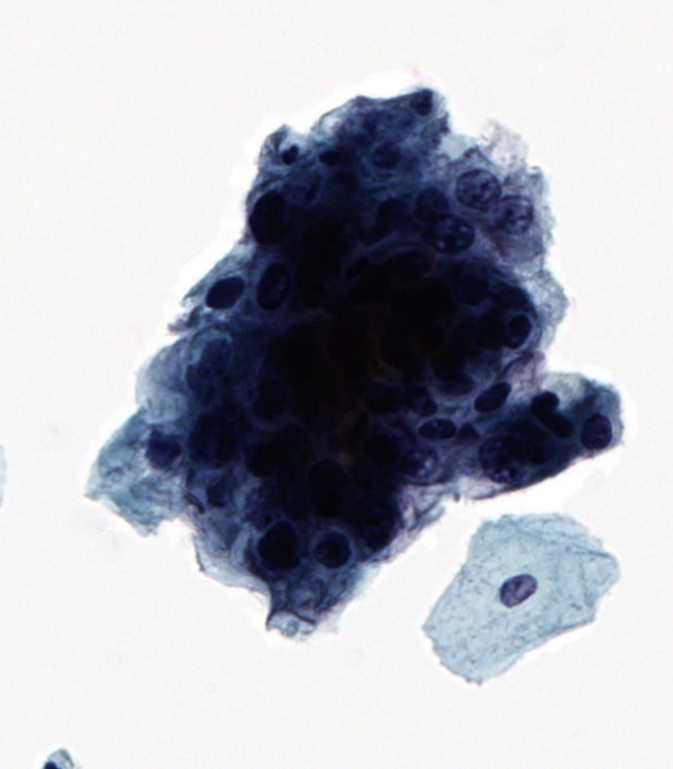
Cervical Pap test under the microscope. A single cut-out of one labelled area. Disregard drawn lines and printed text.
{"finding": "LSIL", "category": "epithelial cell abnormality, squamous"}